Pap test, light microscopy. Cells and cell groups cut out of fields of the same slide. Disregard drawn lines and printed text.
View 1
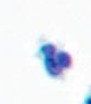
This shows neutrophil(s).
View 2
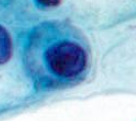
Read as ASC-H.
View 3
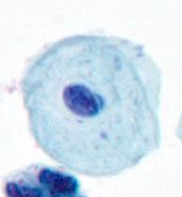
Interpretation: parabasal cell(s).
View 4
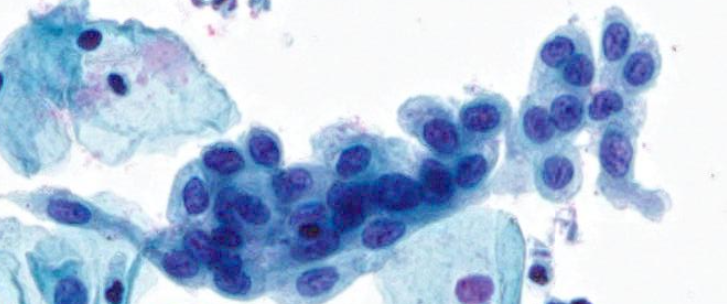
This shows squamous metaplasia.